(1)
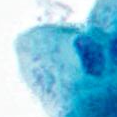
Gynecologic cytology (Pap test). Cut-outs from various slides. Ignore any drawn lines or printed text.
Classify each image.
Interpretation: ASC-US.
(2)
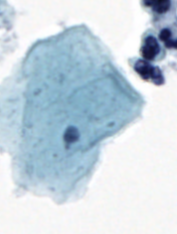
Superficial squamous cell(s). Category: normal cellular component.
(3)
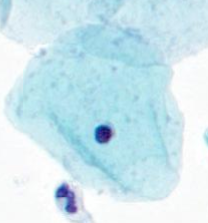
Seen here: superficial squamous cell(s) (category: normal cellular component).
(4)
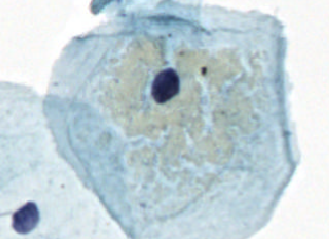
Read as superficial squamous cell(s).
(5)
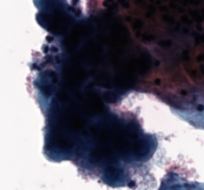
The finding here is cellular changes consistent with herpes simplex virus.